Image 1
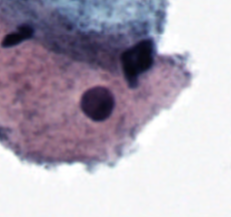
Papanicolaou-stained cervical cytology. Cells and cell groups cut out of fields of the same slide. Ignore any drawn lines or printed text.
Finding: superficial squamous cell(s)
Category: normal cellular component
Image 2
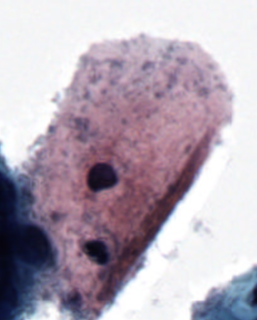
Finding: Gardnerella vaginalis (shift in flora suggestive of bacterial vaginosis)
Category: organism
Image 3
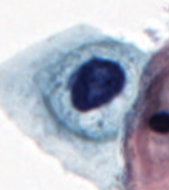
Finding: LSIL
Category: epithelial cell abnormality, squamous
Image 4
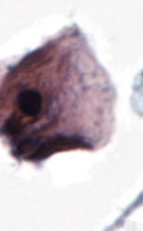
Finding: superficial squamous cell(s)
Category: normal cellular component